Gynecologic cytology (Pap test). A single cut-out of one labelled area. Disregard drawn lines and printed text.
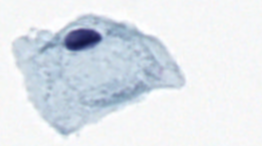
This shows intermediate squamous cell(s).